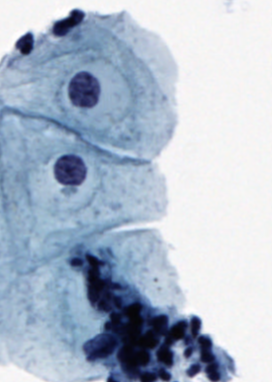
Gynecologic cytology (Pap test).
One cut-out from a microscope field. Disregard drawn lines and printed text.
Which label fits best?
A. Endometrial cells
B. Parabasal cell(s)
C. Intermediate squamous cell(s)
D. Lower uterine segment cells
C. Intermediate squamous cell(s)